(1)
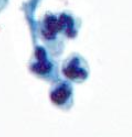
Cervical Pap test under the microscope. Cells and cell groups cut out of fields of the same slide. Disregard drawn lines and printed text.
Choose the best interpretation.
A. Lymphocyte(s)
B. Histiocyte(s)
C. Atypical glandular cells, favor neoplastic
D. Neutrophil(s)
D. Neutrophil(s)
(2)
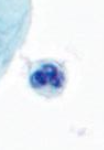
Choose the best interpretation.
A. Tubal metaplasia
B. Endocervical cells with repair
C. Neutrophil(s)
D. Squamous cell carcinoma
C. Neutrophil(s)